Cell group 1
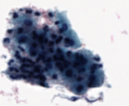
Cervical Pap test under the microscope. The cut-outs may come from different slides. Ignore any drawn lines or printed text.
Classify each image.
Parabasal cell(s). Category: normal cellular component.
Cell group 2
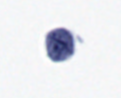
The finding here is lymphocyte(s).
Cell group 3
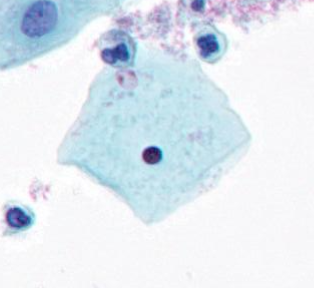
Superficial squamous cell(s).
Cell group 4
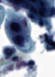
The finding here is high-grade squamous intraepithelial lesion (HSIL).
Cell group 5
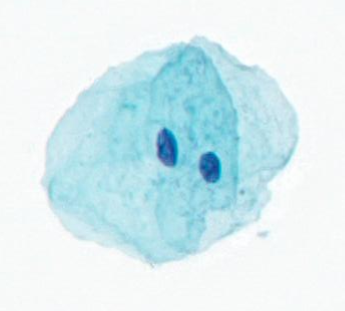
Intermediate squamous cell(s).